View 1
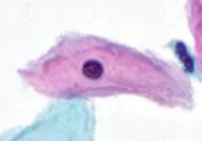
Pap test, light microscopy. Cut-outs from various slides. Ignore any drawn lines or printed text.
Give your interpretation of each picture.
Interpretation: superficial squamous cell(s).
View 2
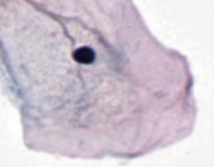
Seen here: superficial squamous cell(s) (category: normal cellular component).
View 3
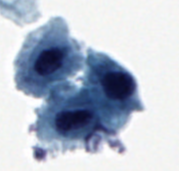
The finding here is parabasal cell(s).
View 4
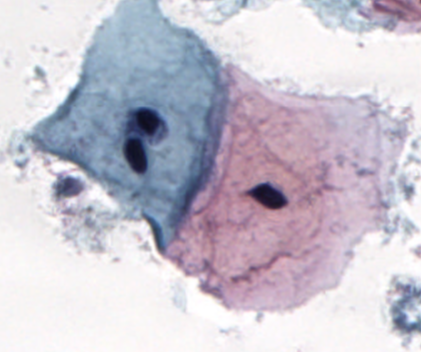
The finding here is superficial squamous cell(s).
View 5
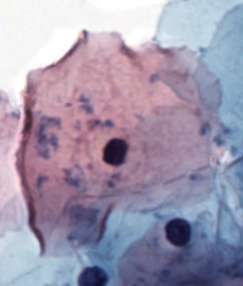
Interpretation: superficial squamous cell(s).
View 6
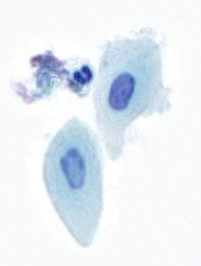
Squamous metaplasia. Category: non-neoplastic finding.
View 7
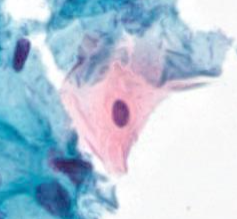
Superficial squamous cell(s). Category: normal cellular component.
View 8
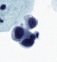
Interpretation: high-grade squamous intraepithelial lesion (HSIL).